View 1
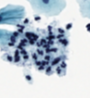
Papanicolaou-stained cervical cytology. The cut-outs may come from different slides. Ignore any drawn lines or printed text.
Finding: polymorphonuclear neutrophil(s)
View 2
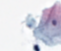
Finding: Trichomonas vaginalis
Category: organism
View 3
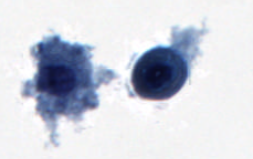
Finding: basal cell(s)
Category: normal cellular component